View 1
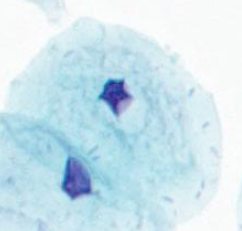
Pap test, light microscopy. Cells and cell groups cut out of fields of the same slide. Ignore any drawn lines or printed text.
{"finding": "superficial squamous cell(s)", "category": "normal cellular component"}
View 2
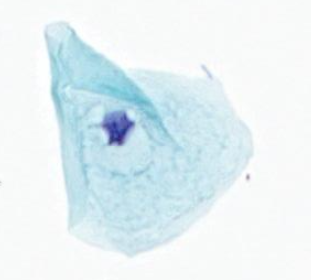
{"finding": "superficial squamous cell(s)", "category": "normal cellular component"}